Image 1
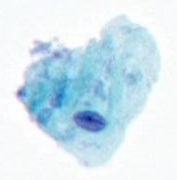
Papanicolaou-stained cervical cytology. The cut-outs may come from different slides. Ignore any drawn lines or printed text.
Seen here: Gardnerella vaginalis (shift in flora suggestive of bacterial vaginosis) (category: organism).
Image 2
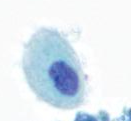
This shows parabasal cell(s).
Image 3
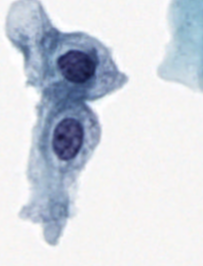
The finding here is atypical squamous cells of undetermined significance (ASC-US).
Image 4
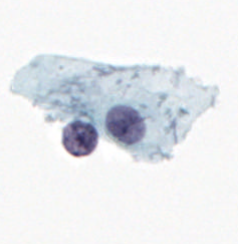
Seen here: intermediate squamous cell(s) (category: normal cellular component).
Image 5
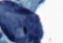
Gardnerella vaginalis (shift in flora suggestive of bacterial vaginosis).
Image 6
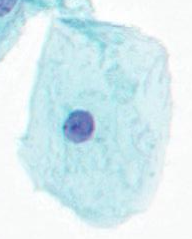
The finding here is intermediate squamous cell(s).